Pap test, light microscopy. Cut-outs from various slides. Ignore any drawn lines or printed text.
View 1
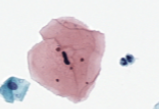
This shows superficial squamous cell(s).
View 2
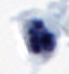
The finding here is polymorphonuclear neutrophil(s).
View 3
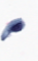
Atypical squamous cells, cannot exclude HSIL (ASC-H).
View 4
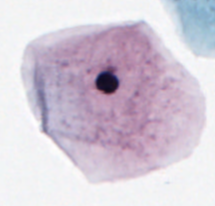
Read as superficial squamous cell(s).